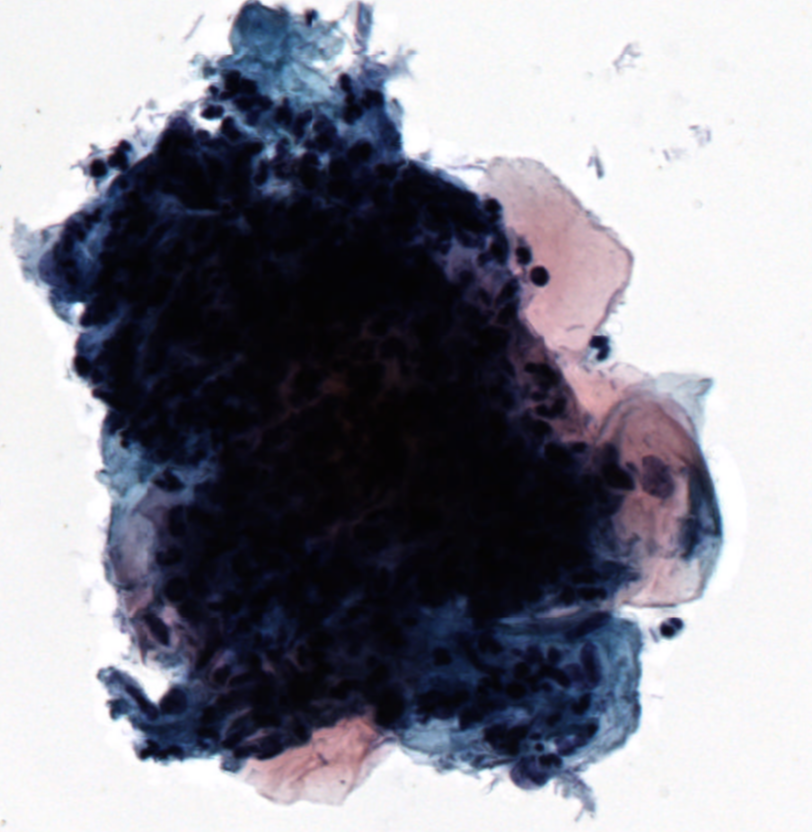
Cervical Pap test under the microscope.
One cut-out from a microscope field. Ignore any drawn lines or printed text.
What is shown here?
The finding here is polymorphonuclear neutrophil(s).